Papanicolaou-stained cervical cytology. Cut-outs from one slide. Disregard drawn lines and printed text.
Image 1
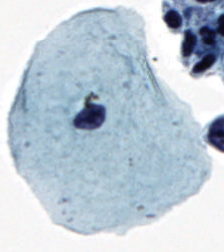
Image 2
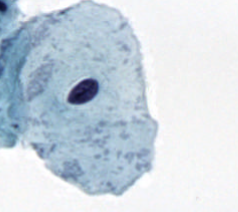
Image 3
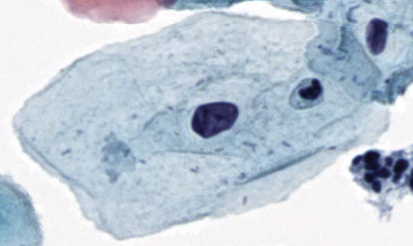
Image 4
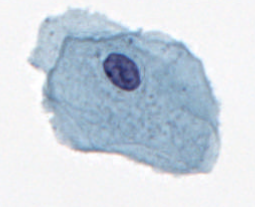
Image 1: superficial squamous cell(s)
Image 2: superficial squamous cell(s)
Image 3: intermediate squamous cell(s)
Image 4: intermediate squamous cell(s)